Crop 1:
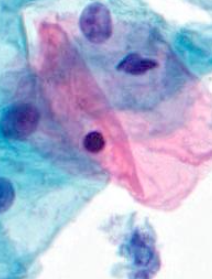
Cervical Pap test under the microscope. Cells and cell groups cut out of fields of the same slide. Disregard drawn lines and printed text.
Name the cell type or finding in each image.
This shows superficial squamous cell(s).
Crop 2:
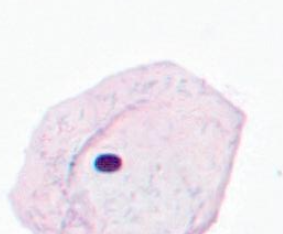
This shows superficial squamous cell(s).
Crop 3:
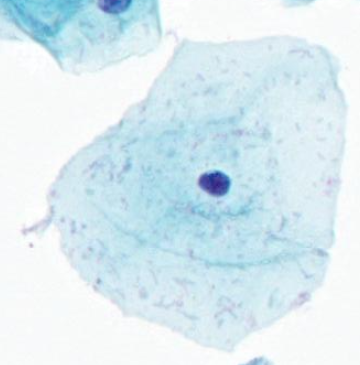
Interpretation: superficial squamous cell(s).
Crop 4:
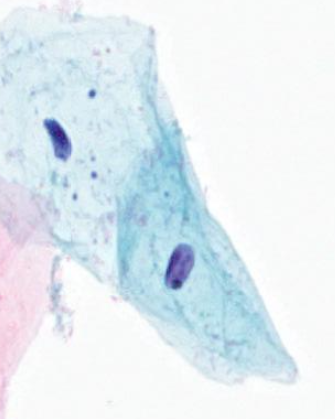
Superficial squamous cell(s).